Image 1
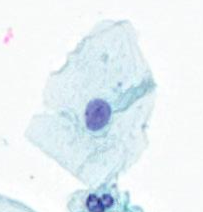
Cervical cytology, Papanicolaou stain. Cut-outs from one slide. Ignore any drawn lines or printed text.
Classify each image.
Intermediate squamous cell(s). Category: normal cellular component.
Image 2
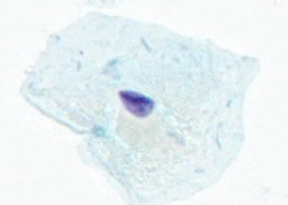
This shows intermediate squamous cell(s).
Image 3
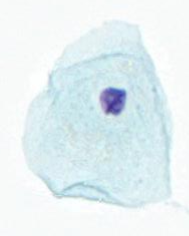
The finding here is intermediate squamous cell(s).
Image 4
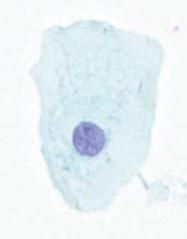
Intermediate squamous cell(s).